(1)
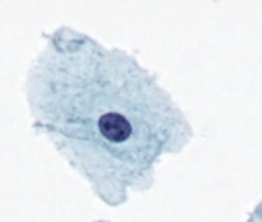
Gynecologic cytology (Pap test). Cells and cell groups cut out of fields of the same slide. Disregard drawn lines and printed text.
Finding: intermediate squamous cell(s)
Category: normal cellular component
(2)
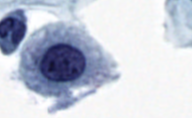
Finding: squamous metaplasia
Category: non-neoplastic finding
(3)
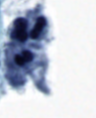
Finding: polymorphonuclear neutrophil(s)
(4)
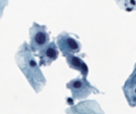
Finding: squamous metaplasia
Category: non-neoplastic finding
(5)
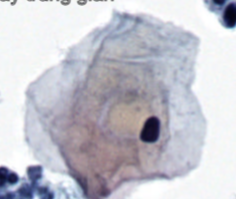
Finding: superficial squamous cell(s)
Category: normal cellular component